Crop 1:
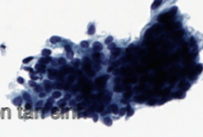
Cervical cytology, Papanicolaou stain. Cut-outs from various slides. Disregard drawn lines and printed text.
Finding: atypical squamous cells, cannot exclude HSIL (ASC-H)
Category: epithelial cell abnormality, squamous
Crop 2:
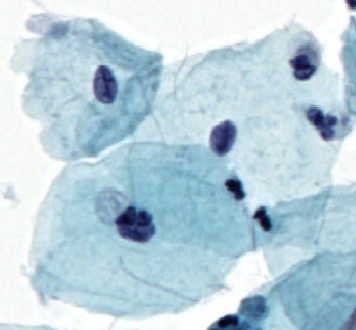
Finding: intermediate squamous cell(s)
Category: normal cellular component
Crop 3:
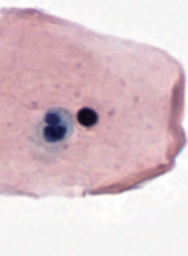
Finding: superficial squamous cell(s)
Category: normal cellular component
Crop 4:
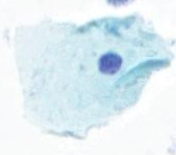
Finding: intermediate squamous cell(s)
Category: normal cellular component
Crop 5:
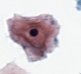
Finding: Gardnerella vaginalis (shift in flora suggestive of bacterial vaginosis)
Category: organism
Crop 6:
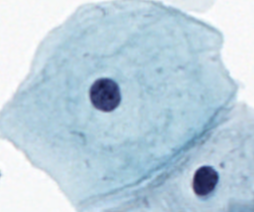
Finding: intermediate squamous cell(s)
Category: normal cellular component
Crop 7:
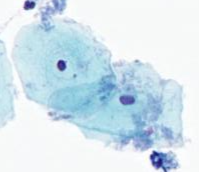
Finding: intermediate squamous cell(s)
Category: normal cellular component
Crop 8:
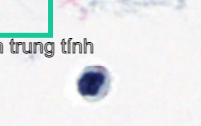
Finding: neutrophil(s)